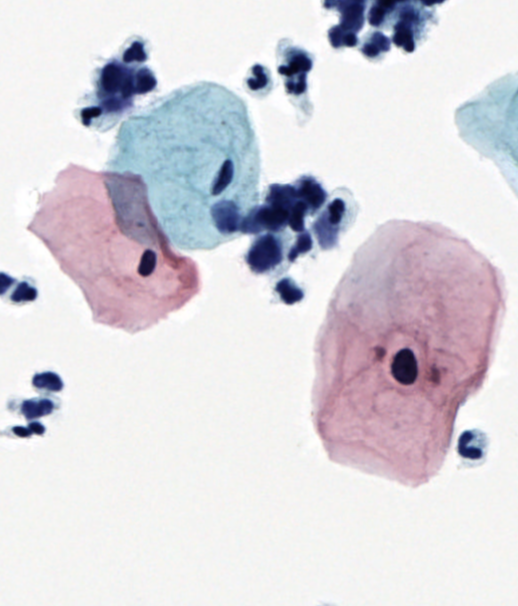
Cervical Pap test under the microscope.
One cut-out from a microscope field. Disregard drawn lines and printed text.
Finding: superficial squamous cell(s)
Category: normal cellular component